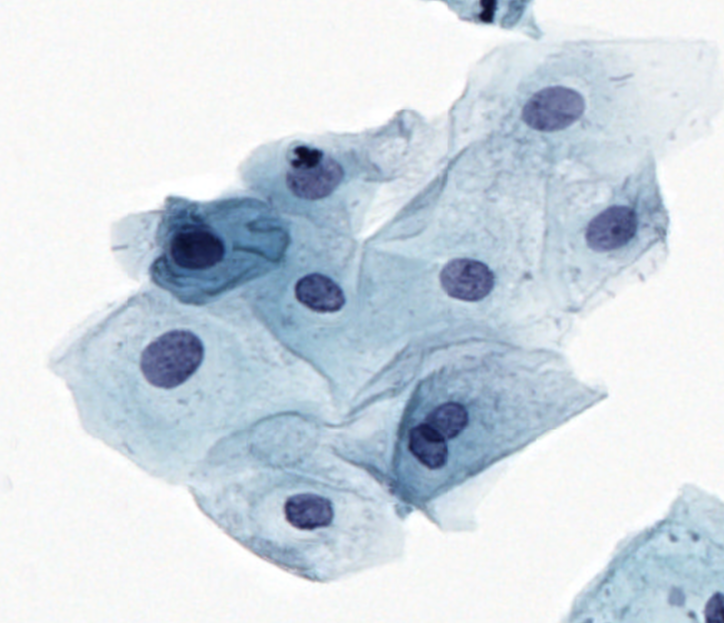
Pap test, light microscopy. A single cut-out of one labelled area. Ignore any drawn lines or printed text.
The finding here is intermediate squamous cell(s).